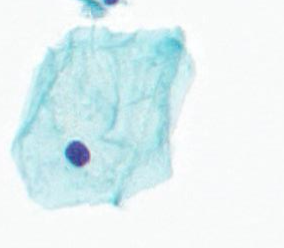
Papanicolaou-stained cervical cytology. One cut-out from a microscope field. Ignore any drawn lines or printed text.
Read as superficial squamous cell(s).